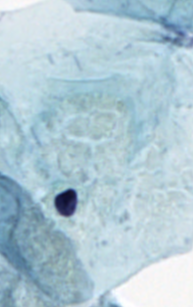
Cervical cytology, Papanicolaou stain.
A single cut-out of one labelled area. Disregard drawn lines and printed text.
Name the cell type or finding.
Interpretation: superficial squamous cell(s).